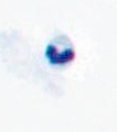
Cervical Pap test under the microscope.
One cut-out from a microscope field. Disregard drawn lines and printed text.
This shows polymorphonuclear neutrophil(s).